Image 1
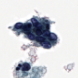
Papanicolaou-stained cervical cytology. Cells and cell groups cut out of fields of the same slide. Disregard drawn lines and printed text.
{"finding": "HSIL", "category": "epithelial cell abnormality, squamous"}
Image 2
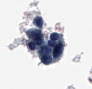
{"finding": "HSIL", "category": "epithelial cell abnormality, squamous"}
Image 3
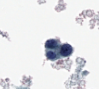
{"finding": "HSIL", "category": "epithelial cell abnormality, squamous"}
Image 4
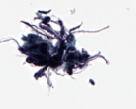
{"finding": "HSIL", "category": "epithelial cell abnormality, squamous"}
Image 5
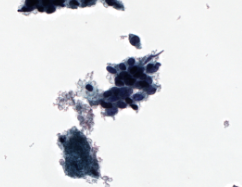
{"finding": "HSIL", "category": "epithelial cell abnormality, squamous"}